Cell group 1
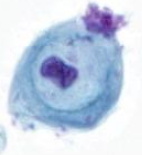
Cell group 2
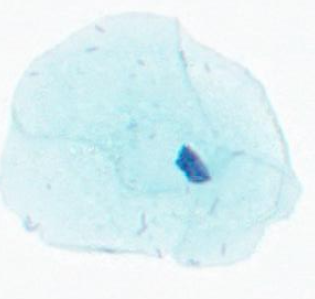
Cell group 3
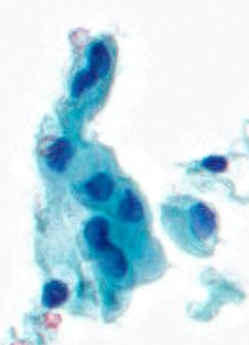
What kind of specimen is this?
Papanicolaou-stained cervical cytology.
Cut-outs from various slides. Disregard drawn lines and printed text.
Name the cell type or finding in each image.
Cell group 1: LSIL
Cell group 2: superficial squamous cell(s)
Cell group 3: squamous metaplasia